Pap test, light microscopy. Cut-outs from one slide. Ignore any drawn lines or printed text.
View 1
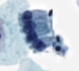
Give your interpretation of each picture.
Read as endocervical glandular cell(s).
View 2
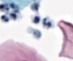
Seen here: Trichomonas vaginalis (category: organism).
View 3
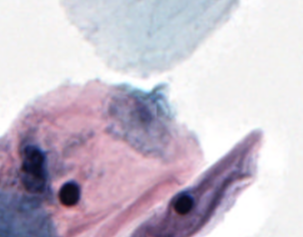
This shows Trichomonas vaginalis.
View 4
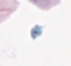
Trichomonas vaginalis. Category: organism.